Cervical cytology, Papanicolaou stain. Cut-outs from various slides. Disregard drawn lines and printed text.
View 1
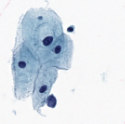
Read as intermediate squamous cell(s).
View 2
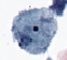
Seen here: shift in flora suggestive of bacterial vaginosis (category: organism).
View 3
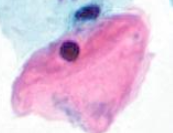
Read as superficial squamous cell(s).
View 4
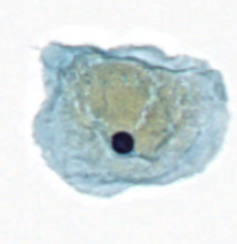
Seen here: superficial squamous cell(s) (category: normal cellular component).
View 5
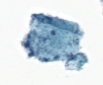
Shift in flora suggestive of bacterial vaginosis. Category: organism.